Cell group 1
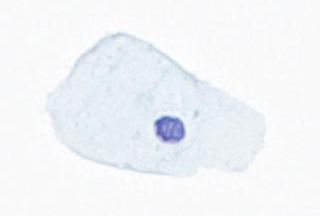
Pap test, light microscopy.
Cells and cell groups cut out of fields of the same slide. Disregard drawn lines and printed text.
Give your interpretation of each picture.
This shows intermediate squamous cell(s).
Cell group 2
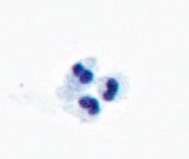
Interpretation: neutrophil(s).
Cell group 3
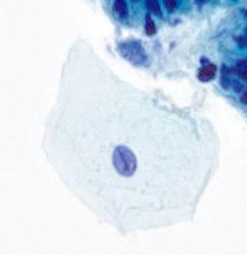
Intermediate squamous cell(s).